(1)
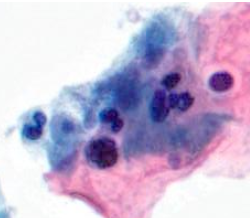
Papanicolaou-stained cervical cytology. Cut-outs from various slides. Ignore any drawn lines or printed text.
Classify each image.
Interpretation: Trichomonas vaginalis.
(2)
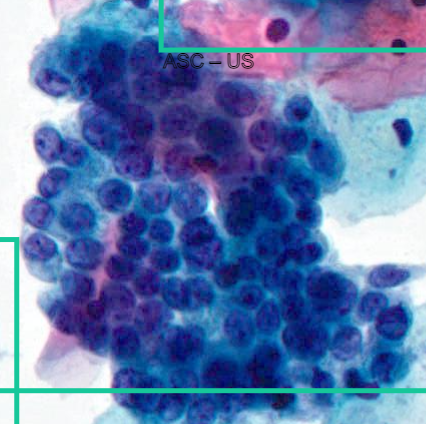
Interpretation: endocervical cell(s).
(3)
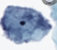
This shows Gardnerella vaginalis.